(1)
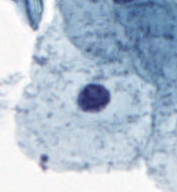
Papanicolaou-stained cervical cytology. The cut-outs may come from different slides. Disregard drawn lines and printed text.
{"finding": "intermediate squamous cell(s)", "category": "normal cellular component"}
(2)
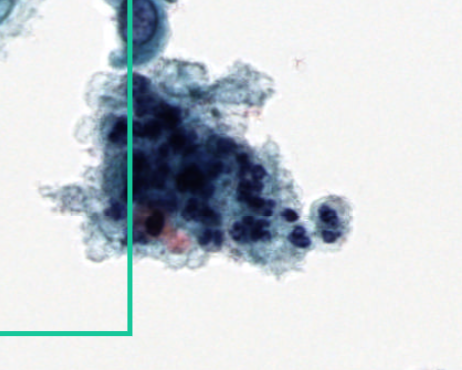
{"finding": "neutrophil(s)"}
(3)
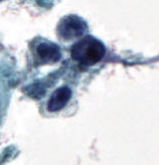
{"finding": "HSIL", "category": "epithelial cell abnormality, squamous"}
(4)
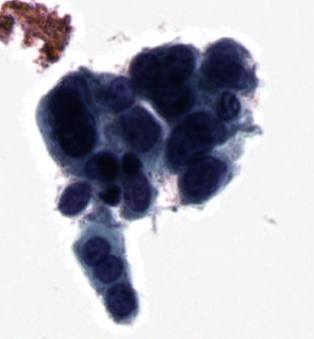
{"finding": "atypical glandular cells, NOS", "category": "epithelial cell abnormality, glandular"}